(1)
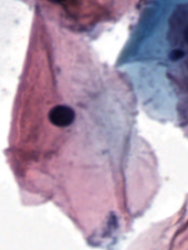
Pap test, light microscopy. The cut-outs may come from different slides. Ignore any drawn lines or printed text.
Seen here: superficial squamous cell(s) (category: normal cellular component).
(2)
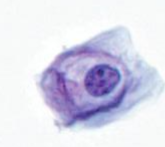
The finding here is low-grade squamous intraepithelial lesion (LSIL).
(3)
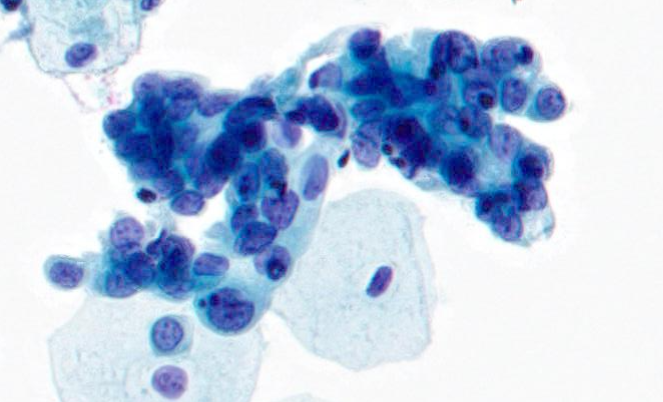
Seen here: atypical endocervical cells, not otherwise specified (category: epithelial cell abnormality, glandular).